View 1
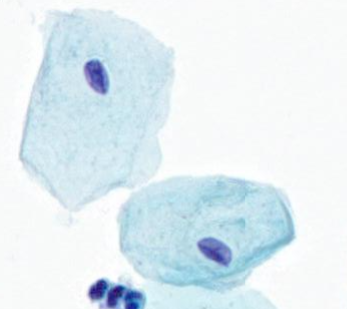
Papanicolaou-stained cervical cytology.
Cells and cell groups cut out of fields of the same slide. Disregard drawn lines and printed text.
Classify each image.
Seen here: intermediate squamous cell(s) (category: normal cellular component).
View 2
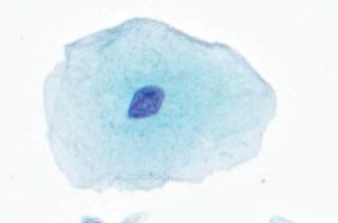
Intermediate squamous cell(s).